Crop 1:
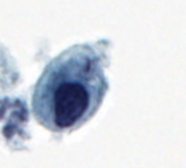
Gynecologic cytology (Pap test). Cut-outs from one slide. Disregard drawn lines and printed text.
The finding here is atypical squamous cells, cannot exclude HSIL (ASC-H).
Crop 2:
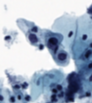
Interpretation: atypical squamous cells, cannot exclude HSIL (ASC-H).